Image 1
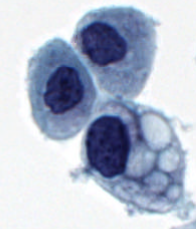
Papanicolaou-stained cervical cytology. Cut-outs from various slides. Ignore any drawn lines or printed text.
Read as high-grade squamous intraepithelial lesion (HSIL).
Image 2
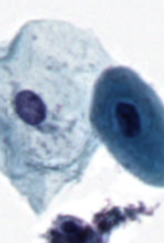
Interpretation: intermediate squamous cell(s).
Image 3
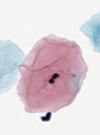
This shows superficial squamous cell(s).
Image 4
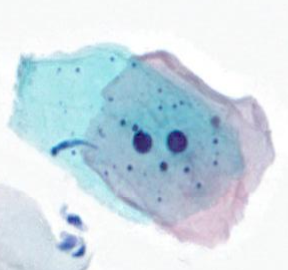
The finding here is superficial squamous cell(s).